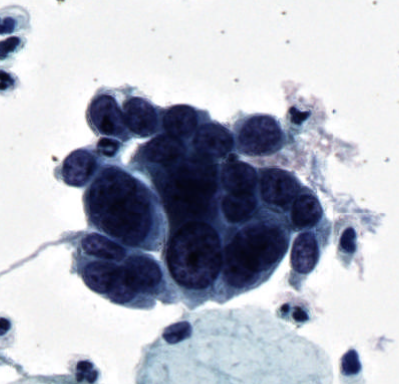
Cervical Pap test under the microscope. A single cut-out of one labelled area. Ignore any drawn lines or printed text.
Finding: adenocarcinoma, NOS
Category: epithelial cell abnormality, glandular